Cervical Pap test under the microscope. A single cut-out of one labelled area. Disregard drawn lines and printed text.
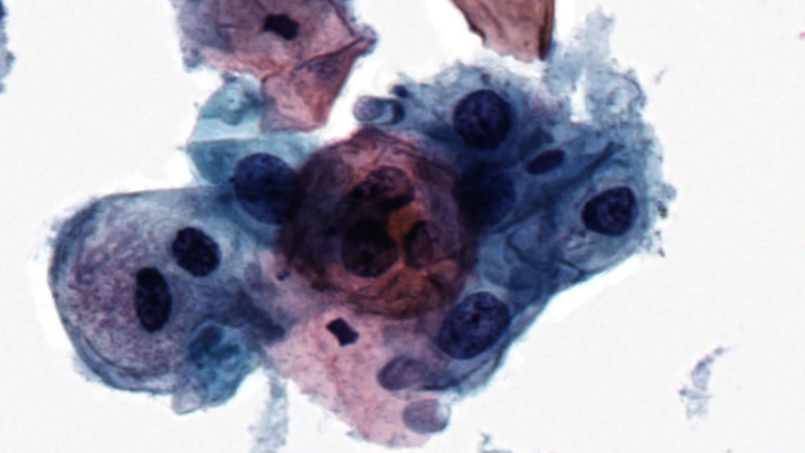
Finding: LSIL
Category: epithelial cell abnormality, squamous